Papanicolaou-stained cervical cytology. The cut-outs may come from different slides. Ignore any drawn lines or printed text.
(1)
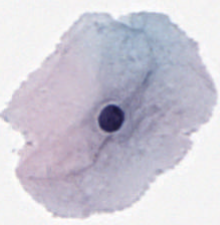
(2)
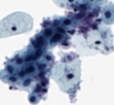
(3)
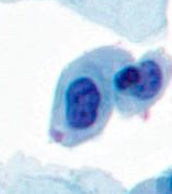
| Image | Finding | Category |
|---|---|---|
| 1 | intermediate squamous cell(s) | normal cellular component |
| 2 | ASC-H | epithelial cell abnormality, squamous |
| 3 | ASC-H | epithelial cell abnormality, squamous |